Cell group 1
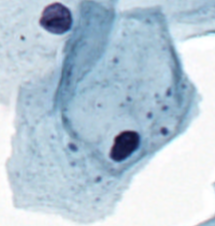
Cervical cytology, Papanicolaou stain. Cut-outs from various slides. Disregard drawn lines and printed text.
Finding: superficial squamous cell(s)
Category: normal cellular component
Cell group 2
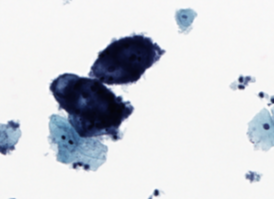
Finding: shift in flora suggestive of bacterial vaginosis
Category: organism
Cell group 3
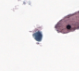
Finding: Trichomonas vaginalis
Category: organism
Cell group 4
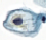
Finding: LSIL
Category: epithelial cell abnormality, squamous
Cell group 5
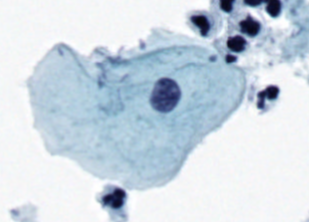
Finding: intermediate squamous cell(s)
Category: normal cellular component
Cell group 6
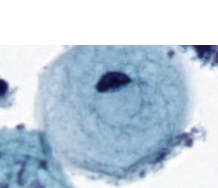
Finding: superficial squamous cell(s)
Category: normal cellular component